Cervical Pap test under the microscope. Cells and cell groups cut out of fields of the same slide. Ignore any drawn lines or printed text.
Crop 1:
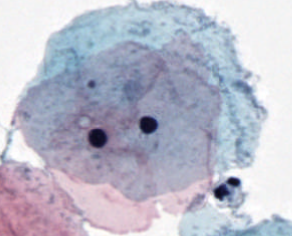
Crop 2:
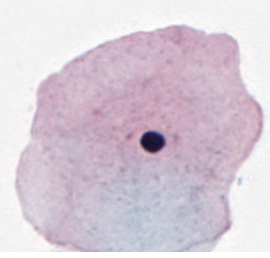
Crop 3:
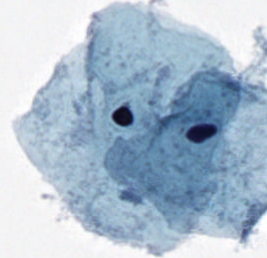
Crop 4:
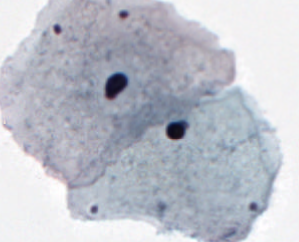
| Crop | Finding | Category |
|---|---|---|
| 1 | superficial squamous cell(s) | normal cellular component |
| 2 | superficial squamous cell(s) | normal cellular component |
| 3 | superficial squamous cell(s) | normal cellular component |
| 4 | superficial squamous cell(s) | normal cellular component |